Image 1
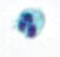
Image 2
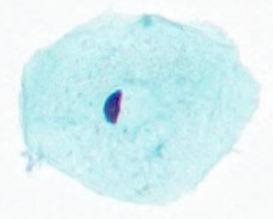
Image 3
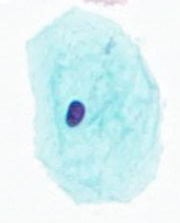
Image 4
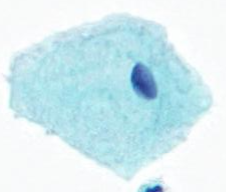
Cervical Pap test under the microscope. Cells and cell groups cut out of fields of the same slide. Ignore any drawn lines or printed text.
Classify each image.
Image 1: neutrophil(s)
Image 2: superficial squamous cell(s)
Image 3: superficial squamous cell(s)
Image 4: intermediate squamous cell(s)